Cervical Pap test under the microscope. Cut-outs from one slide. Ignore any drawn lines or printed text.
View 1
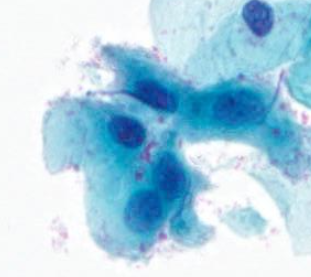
This shows squamous metaplasia.
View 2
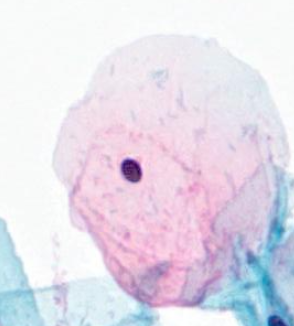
Superficial squamous cell(s).
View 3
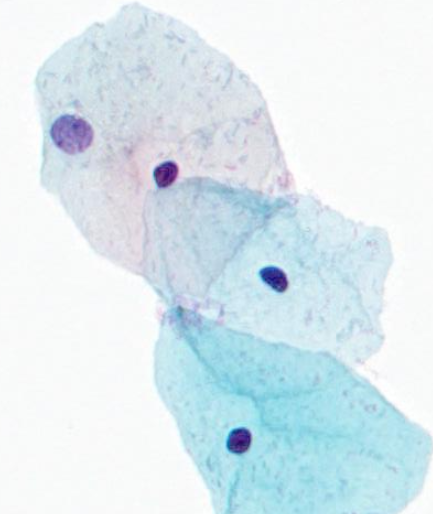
Superficial squamous cell(s). Category: normal cellular component.
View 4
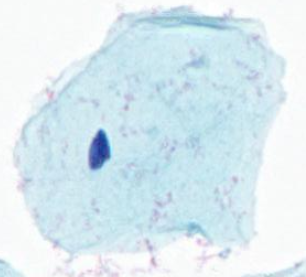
This shows superficial squamous cell(s).
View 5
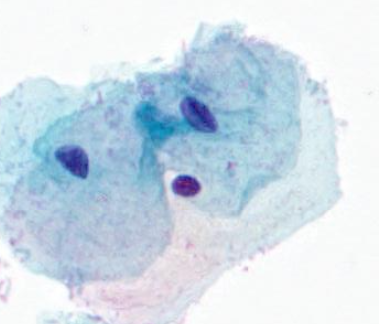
Interpretation: superficial squamous cell(s).